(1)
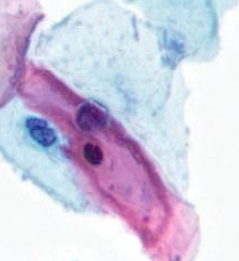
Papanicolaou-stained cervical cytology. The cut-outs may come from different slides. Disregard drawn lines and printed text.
Interpretation: superficial squamous cell(s).
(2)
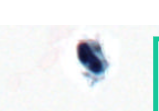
Interpretation: polymorphonuclear neutrophil(s).
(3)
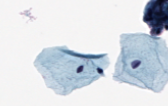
Intermediate squamous cell(s). Category: normal cellular component.
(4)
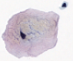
Superficial squamous cell(s).
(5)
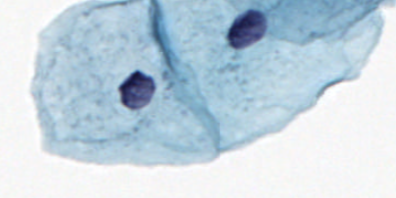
Intermediate squamous cell(s).
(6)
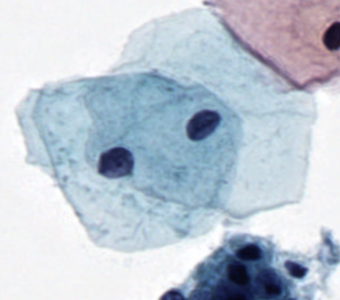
Interpretation: intermediate squamous cell(s).